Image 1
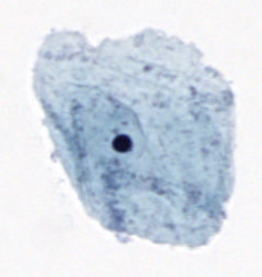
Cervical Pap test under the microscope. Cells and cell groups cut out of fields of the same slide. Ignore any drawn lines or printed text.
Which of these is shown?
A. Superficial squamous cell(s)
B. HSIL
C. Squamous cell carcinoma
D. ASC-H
A. Superficial squamous cell(s)
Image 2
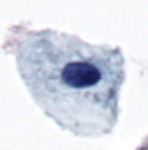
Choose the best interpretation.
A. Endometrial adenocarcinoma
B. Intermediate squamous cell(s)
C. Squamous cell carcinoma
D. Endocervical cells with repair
B. Intermediate squamous cell(s)